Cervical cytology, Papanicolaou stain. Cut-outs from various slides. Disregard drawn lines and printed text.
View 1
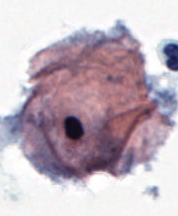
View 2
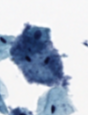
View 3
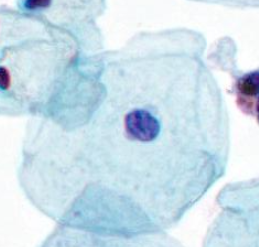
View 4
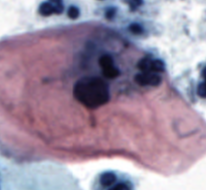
View 1: superficial squamous cell(s)
View 2: Gardnerella vaginalis
View 3: intermediate squamous cell(s)
View 4: superficial squamous cell(s)